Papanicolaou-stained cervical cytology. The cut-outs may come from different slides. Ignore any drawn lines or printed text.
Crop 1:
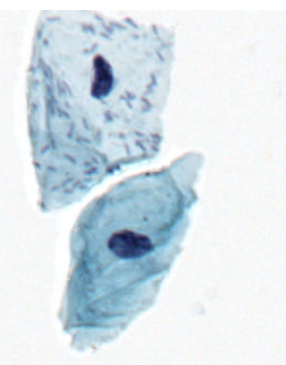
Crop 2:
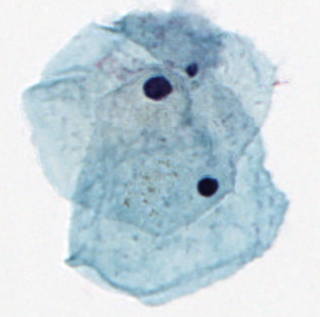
Crop 1: intermediate squamous cell(s)
Crop 2: intermediate squamous cell(s)